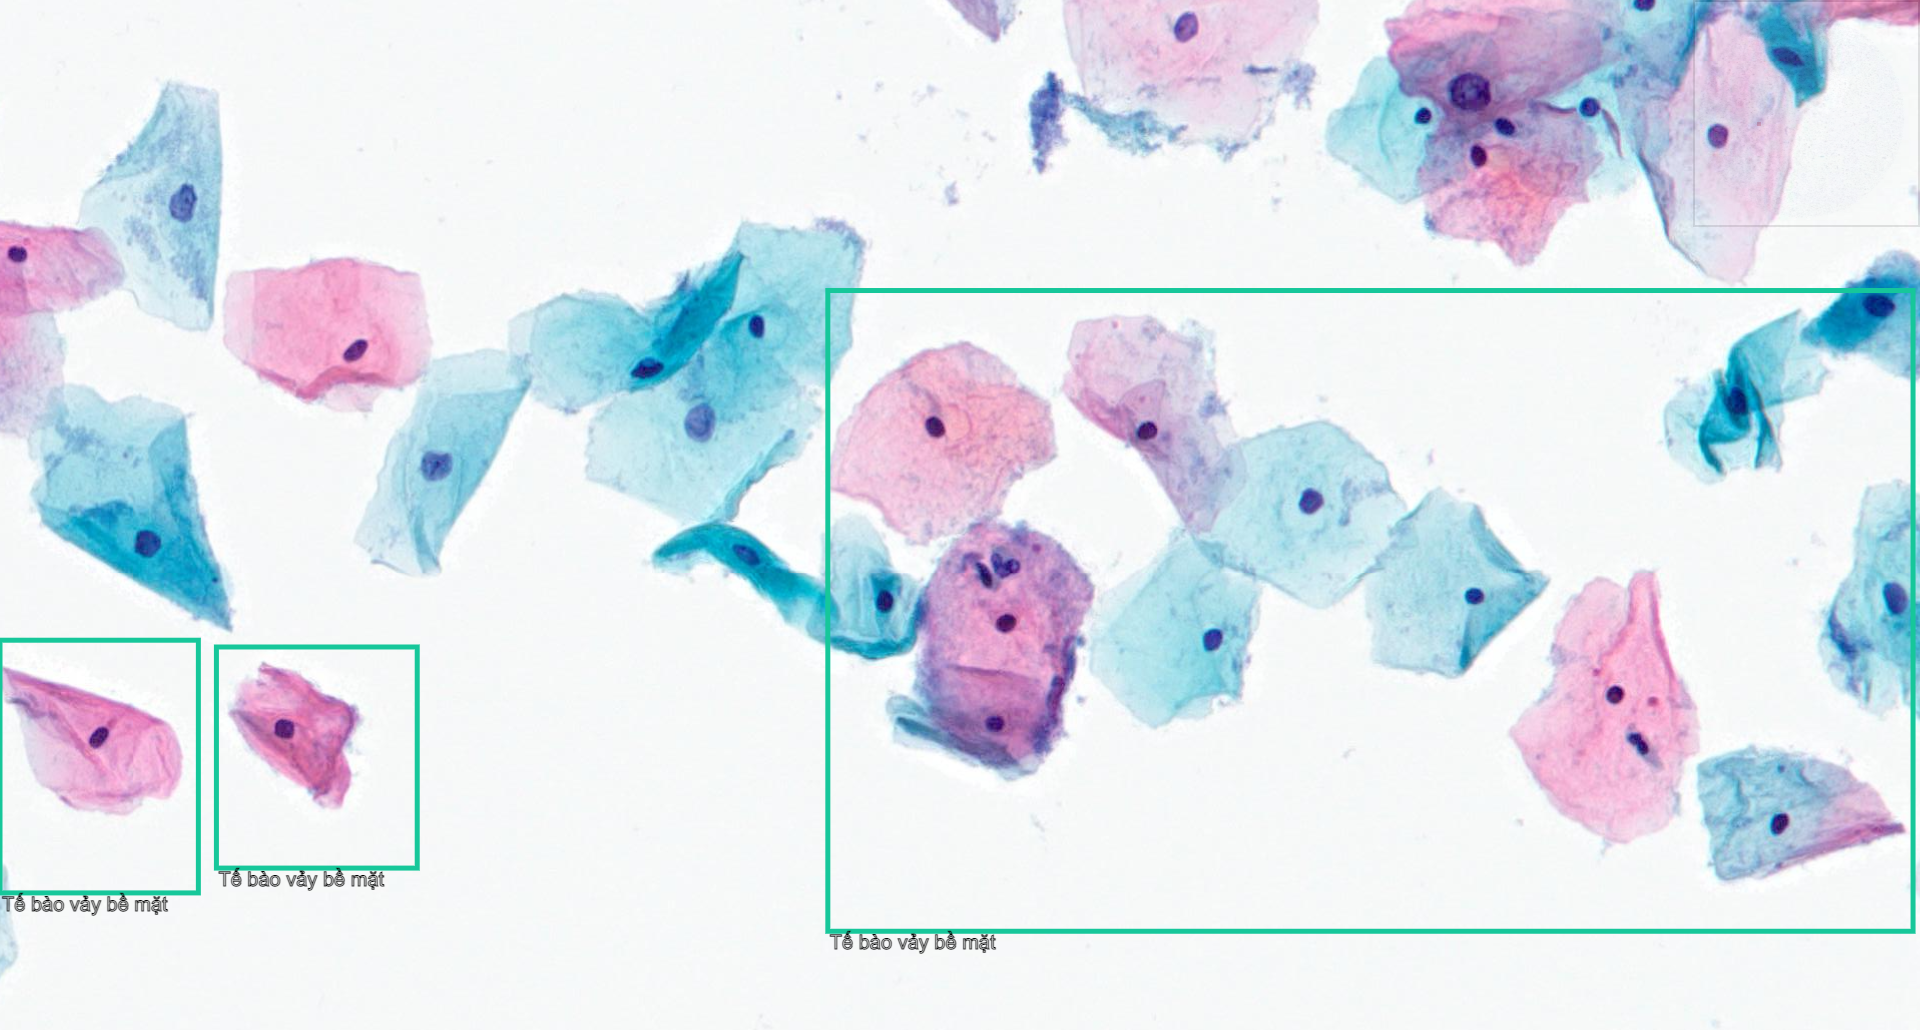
Pap test, light microscopy.
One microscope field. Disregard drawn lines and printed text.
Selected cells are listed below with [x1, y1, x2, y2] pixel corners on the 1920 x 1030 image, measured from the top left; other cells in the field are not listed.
1. Superficial squamous cell(s): [0, 640, 198, 893]
2. Superficial squamous cell(s): [20, 374, 280, 647]
3. Intermediate squamous cell(s): [34, 42, 273, 347]
4. Superficial squamous cell(s): [216, 647, 417, 868]
5. Intermediate squamous cell(s): [341, 187, 877, 649]
6. Superficial squamous cell(s): [828, 291, 1913, 931]